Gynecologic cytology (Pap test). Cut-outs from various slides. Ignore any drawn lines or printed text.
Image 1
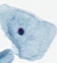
{"finding": "superficial squamous cell(s)", "category": "normal cellular component"}
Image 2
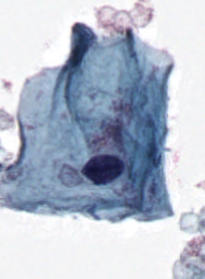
{"finding": "intermediate squamous cell(s)", "category": "normal cellular component"}
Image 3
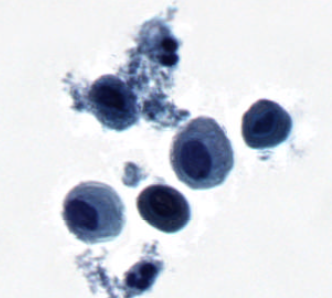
{"finding": "basal cell(s)", "category": "normal cellular component"}
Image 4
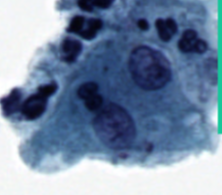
{"finding": "ASC-US", "category": "epithelial cell abnormality, squamous"}